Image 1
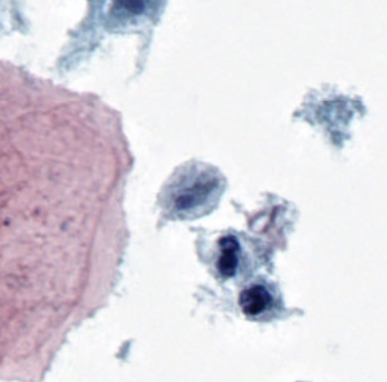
Papanicolaou-stained cervical cytology.
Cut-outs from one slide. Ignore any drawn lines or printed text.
Read as Trichomonas vaginalis.
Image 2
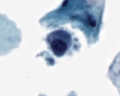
The finding here is basal cell(s).
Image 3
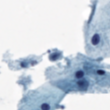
The finding here is Trichomonas vaginalis.
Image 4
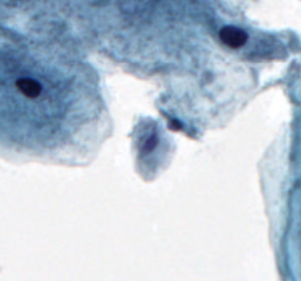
Trichomonas vaginalis.
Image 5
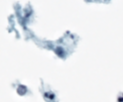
Read as Trichomonas vaginalis.